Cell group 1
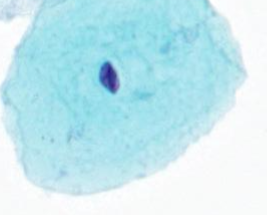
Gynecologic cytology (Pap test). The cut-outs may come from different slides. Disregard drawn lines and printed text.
Superficial squamous cell(s).
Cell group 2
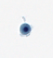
Parabasal cell(s).
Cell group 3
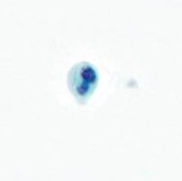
This shows polymorphonuclear neutrophil(s).
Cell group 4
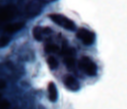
Read as polymorphonuclear neutrophil(s).
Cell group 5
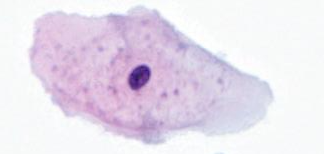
This shows superficial squamous cell(s).